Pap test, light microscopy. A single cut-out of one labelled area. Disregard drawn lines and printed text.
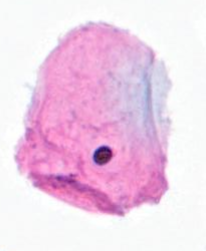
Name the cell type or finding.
The finding here is superficial squamous cell(s).